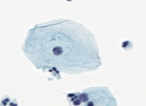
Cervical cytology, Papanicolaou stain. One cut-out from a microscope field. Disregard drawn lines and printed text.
Intermediate squamous cell(s). Category: normal cellular component.